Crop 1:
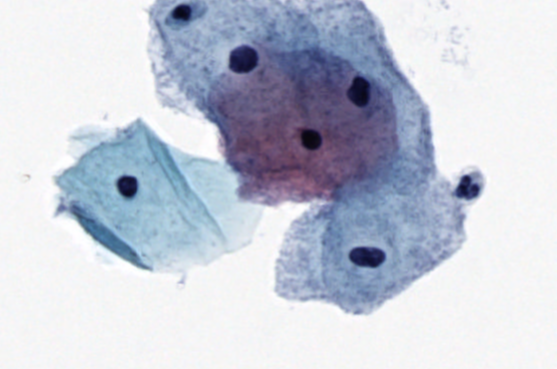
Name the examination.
Gynecologic cytology (Pap test).
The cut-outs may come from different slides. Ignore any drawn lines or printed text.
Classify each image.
Superficial squamous cell(s).
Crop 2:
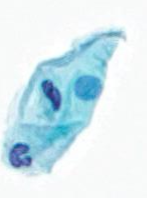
Intermediate squamous cell(s). Category: normal cellular component.
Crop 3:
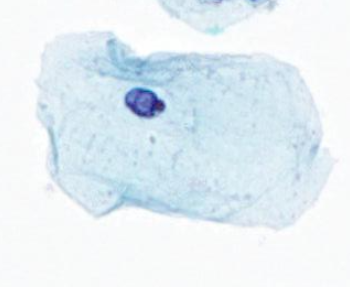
This shows intermediate squamous cell(s).
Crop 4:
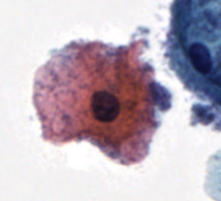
Interpretation: keratotic change.
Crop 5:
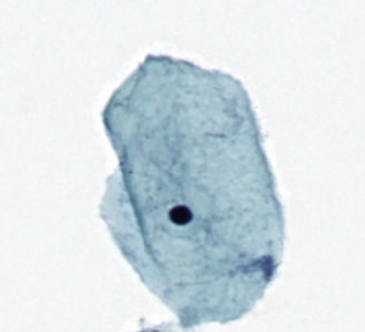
The finding here is superficial squamous cell(s).